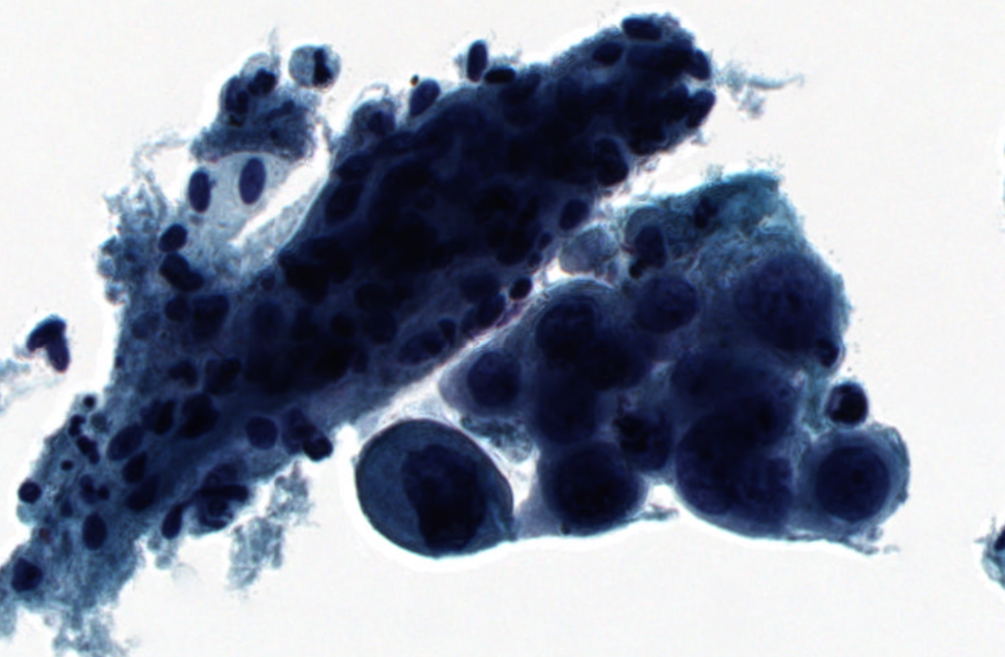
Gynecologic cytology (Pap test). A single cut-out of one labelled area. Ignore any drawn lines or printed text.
{"finding": "adenocarcinoma, NOS", "category": "epithelial cell abnormality, glandular"}